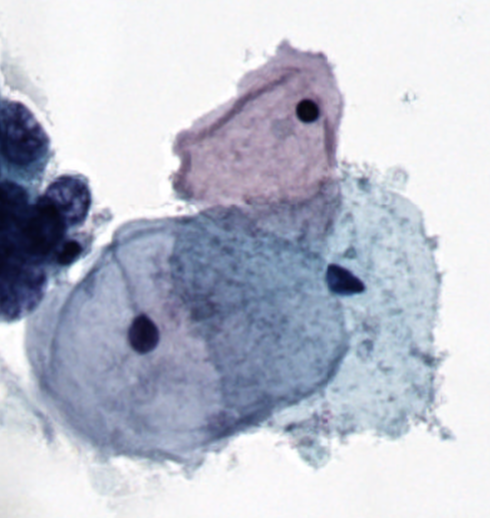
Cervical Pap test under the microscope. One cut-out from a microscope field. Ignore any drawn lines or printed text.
Finding: superficial squamous cell(s)
Category: normal cellular component